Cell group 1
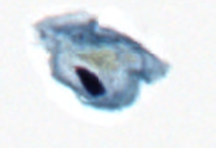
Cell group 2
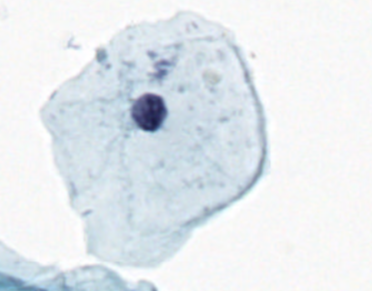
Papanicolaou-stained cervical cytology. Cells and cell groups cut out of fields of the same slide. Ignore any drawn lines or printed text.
Cell group 1: superficial squamous cell(s)
Cell group 2: intermediate squamous cell(s)